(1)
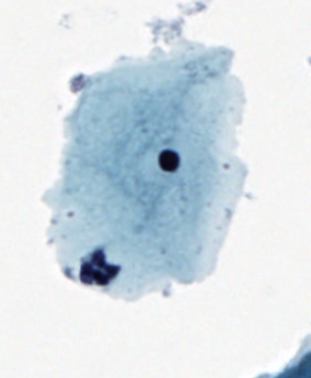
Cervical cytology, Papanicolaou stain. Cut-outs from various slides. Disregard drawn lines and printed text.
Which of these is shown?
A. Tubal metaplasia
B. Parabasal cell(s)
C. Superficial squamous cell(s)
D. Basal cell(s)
C. Superficial squamous cell(s)
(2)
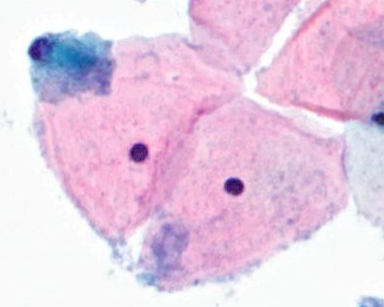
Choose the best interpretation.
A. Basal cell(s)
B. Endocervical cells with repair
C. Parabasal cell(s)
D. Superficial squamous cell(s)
D. Superficial squamous cell(s)
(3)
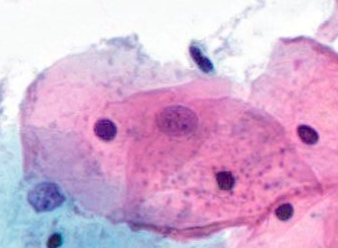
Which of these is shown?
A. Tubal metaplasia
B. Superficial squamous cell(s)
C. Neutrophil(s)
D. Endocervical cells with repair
B. Superficial squamous cell(s)